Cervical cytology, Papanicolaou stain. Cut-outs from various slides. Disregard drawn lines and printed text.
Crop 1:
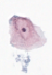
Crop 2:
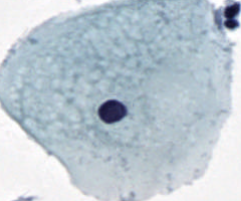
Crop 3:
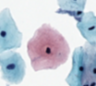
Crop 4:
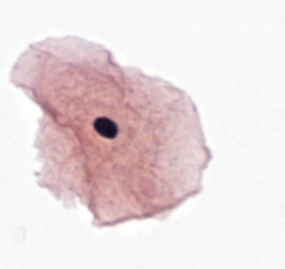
Crop 1: superficial squamous cell(s)
Crop 2: superficial squamous cell(s)
Crop 3: superficial squamous cell(s)
Crop 4: superficial squamous cell(s)